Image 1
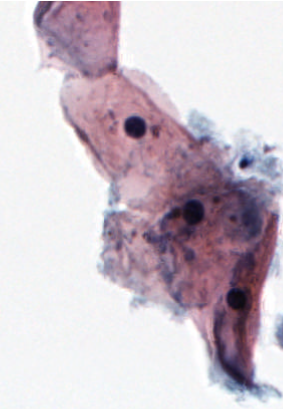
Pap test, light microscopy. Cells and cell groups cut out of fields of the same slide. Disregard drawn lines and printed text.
The finding here is superficial squamous cell(s).
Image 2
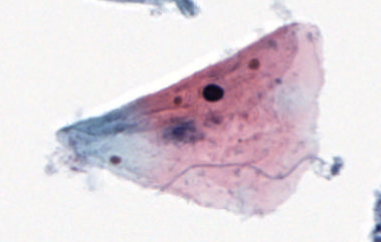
Superficial squamous cell(s).
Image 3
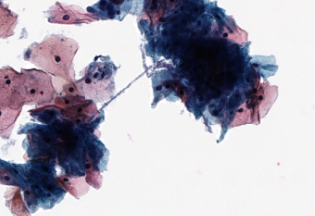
Candida spp. Category: organism.
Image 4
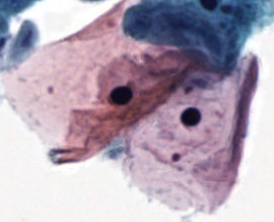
Read as superficial squamous cell(s).
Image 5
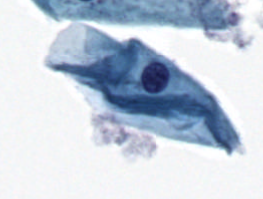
This shows intermediate squamous cell(s).
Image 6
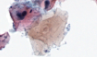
Keratotic change.
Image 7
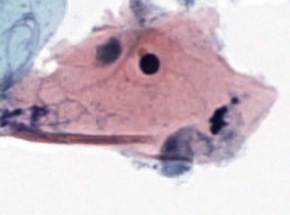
Interpretation: superficial squamous cell(s).
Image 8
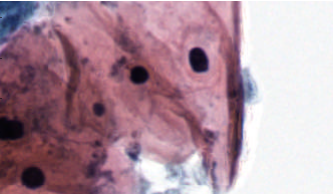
The finding here is superficial squamous cell(s).